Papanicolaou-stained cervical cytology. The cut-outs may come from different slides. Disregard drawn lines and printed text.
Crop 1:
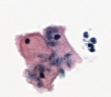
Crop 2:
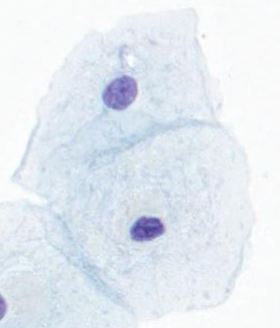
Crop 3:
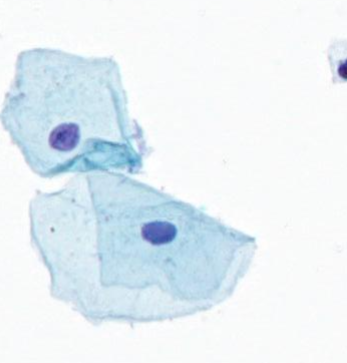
Crop 1: superficial squamous cell(s)
Crop 2: intermediate squamous cell(s)
Crop 3: intermediate squamous cell(s)